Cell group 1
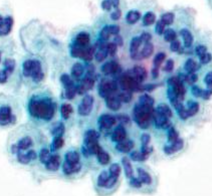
Pap test, light microscopy.
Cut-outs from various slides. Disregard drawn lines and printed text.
Interpretation: polymorphonuclear neutrophil(s).
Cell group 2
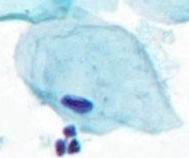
Interpretation: intermediate squamous cell(s).
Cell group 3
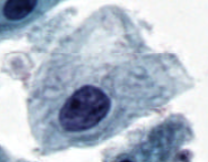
The finding here is squamous cell(s) with repair.
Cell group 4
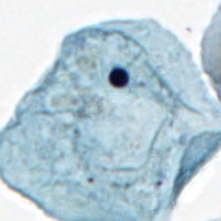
Read as superficial squamous cell(s).
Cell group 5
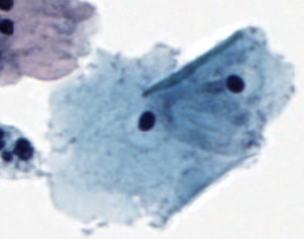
Read as superficial squamous cell(s).
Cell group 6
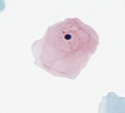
The finding here is superficial squamous cell(s).
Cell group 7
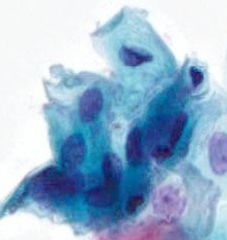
The finding here is squamous metaplasia.
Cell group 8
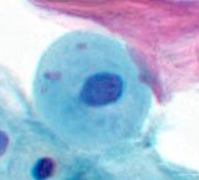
The finding here is squamous metaplasia.